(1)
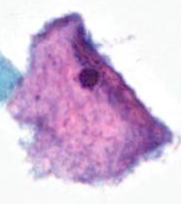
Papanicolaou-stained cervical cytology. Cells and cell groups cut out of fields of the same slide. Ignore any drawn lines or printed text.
Finding: Gardnerella vaginalis (shift in flora suggestive of bacterial vaginosis)
Category: organism
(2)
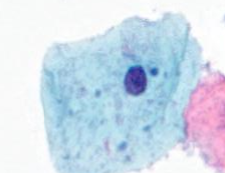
Finding: superficial squamous cell(s)
Category: normal cellular component
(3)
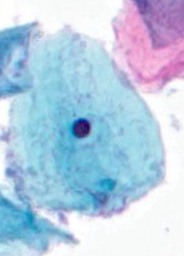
Finding: superficial squamous cell(s)
Category: normal cellular component
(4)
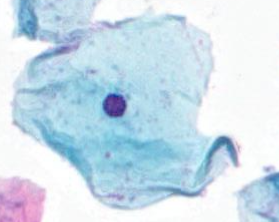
Finding: superficial squamous cell(s)
Category: normal cellular component
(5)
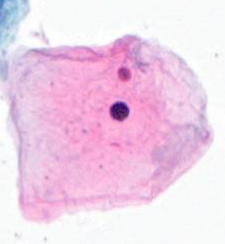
Finding: superficial squamous cell(s)
Category: normal cellular component